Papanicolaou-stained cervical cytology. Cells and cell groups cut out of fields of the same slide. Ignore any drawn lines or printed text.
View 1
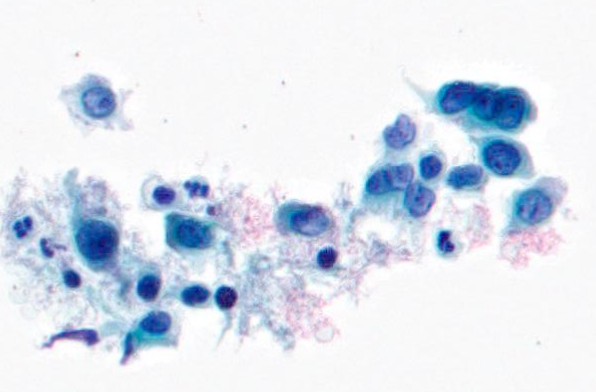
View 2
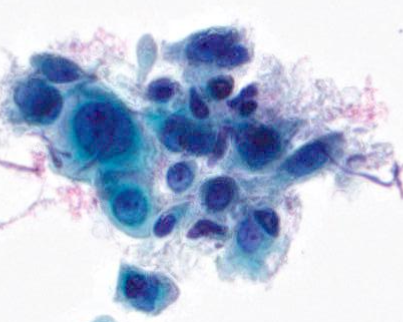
{"view_1": "HSIL", "view_2": "HSIL"}